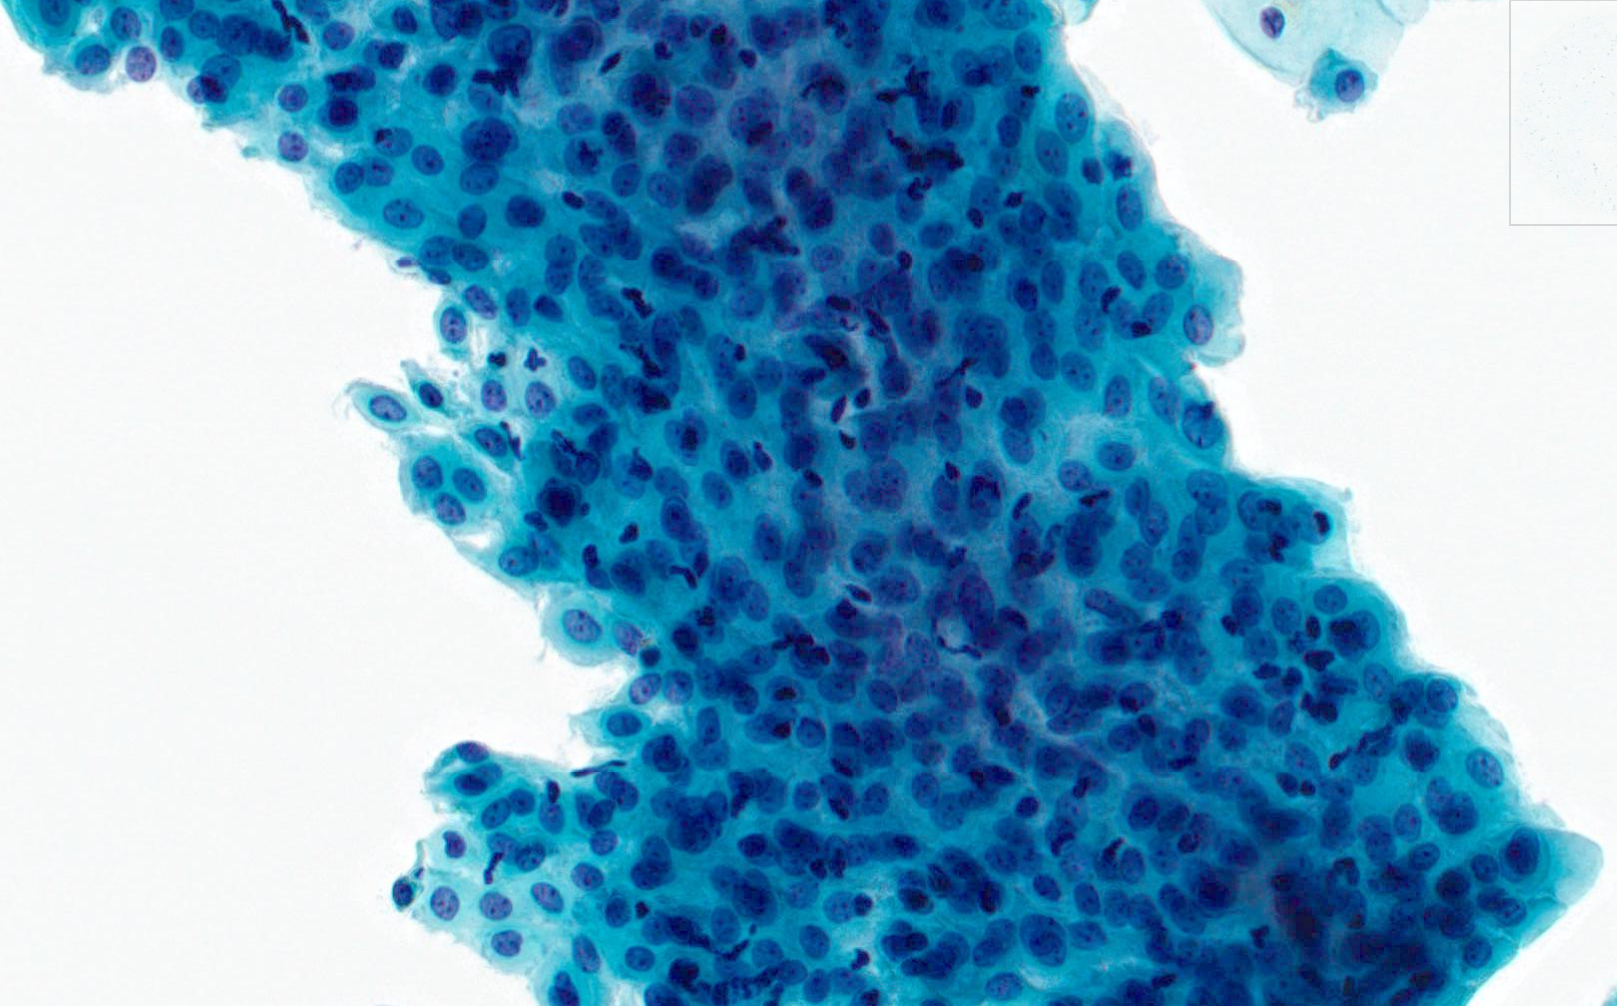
Pap test, light microscopy.
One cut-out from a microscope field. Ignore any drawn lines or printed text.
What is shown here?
Squamous metaplasia. Category: non-neoplastic finding.